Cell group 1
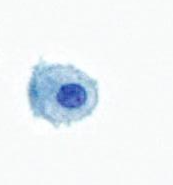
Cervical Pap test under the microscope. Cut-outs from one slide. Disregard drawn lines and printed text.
Parabasal cell(s). Category: normal cellular component.
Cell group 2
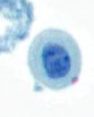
Read as parabasal cell(s).
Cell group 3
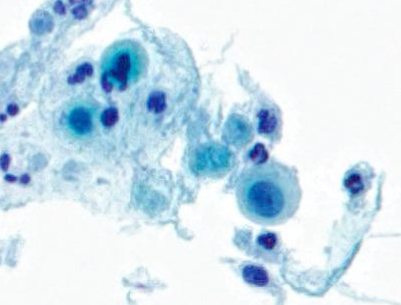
Interpretation: parabasal cell(s).
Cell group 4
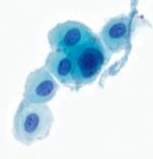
Seen here: parabasal cell(s) (category: normal cellular component).
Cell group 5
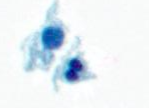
Read as polymorphonuclear neutrophil(s).